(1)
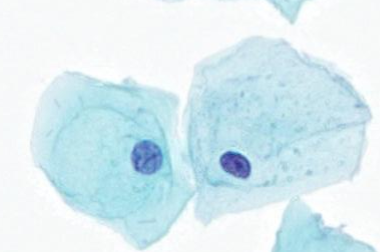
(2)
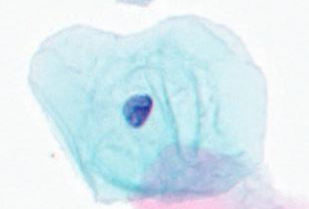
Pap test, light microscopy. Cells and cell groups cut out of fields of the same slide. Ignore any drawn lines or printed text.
{"image_1": "intermediate squamous cell(s)", "image_2": "intermediate squamous cell(s)"}